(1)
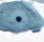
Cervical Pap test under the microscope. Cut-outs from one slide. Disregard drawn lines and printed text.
Read as intermediate squamous cell(s).
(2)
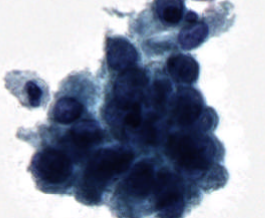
Endocervical cell(s). Category: normal cellular component.
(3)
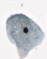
Intermediate squamous cell(s).
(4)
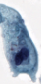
This shows squamous cell(s) with repair.
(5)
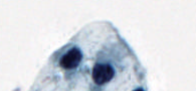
This shows intermediate squamous cell(s).
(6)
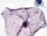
Read as superficial squamous cell(s).
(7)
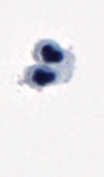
Interpretation: polymorphonuclear neutrophil(s).
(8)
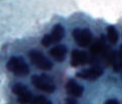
Read as polymorphonuclear neutrophil(s).